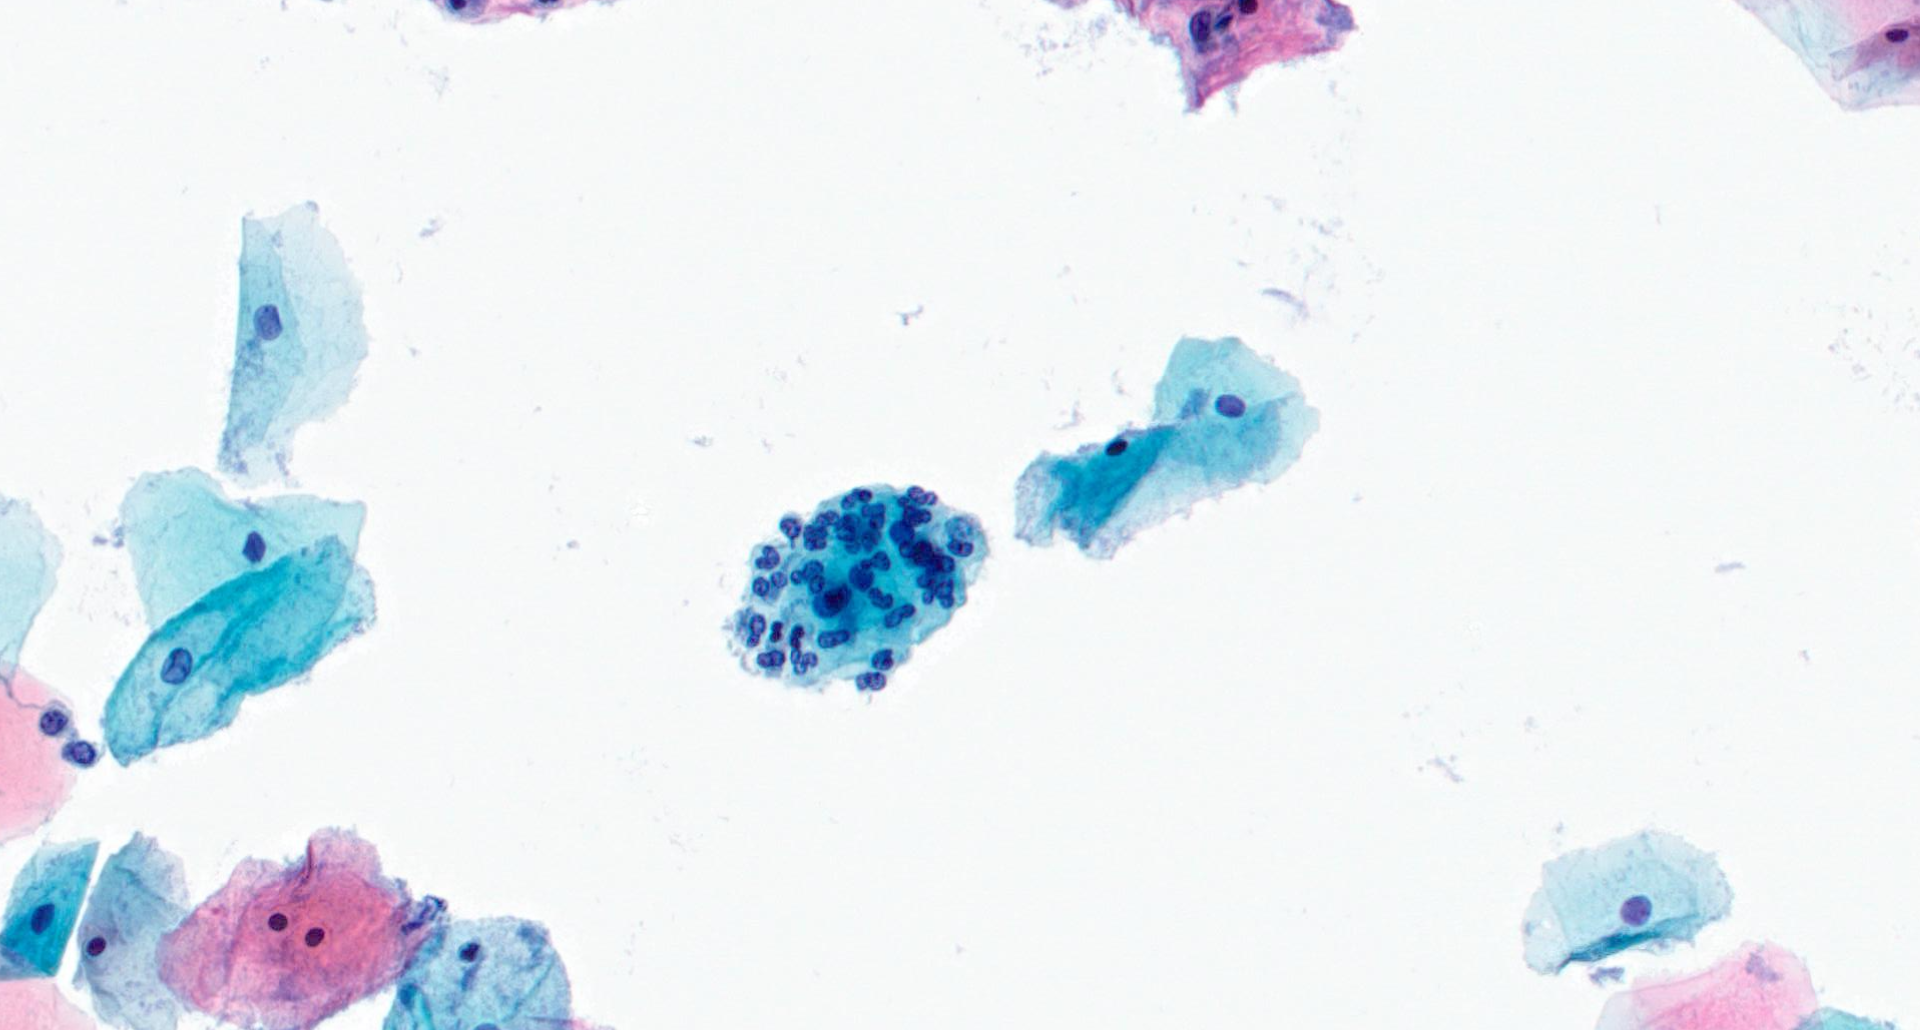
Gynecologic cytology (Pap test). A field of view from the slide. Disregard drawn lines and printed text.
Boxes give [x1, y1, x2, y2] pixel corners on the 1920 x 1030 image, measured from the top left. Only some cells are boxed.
- [72, 196, 433, 769]: intermediate squamous cell(s)
- [165, 830, 458, 1030]: superficial squamous cell(s)
- [990, 315, 1338, 570]: intermediate squamous cell(s)
- [1509, 791, 1746, 981]: intermediate squamous cell(s)